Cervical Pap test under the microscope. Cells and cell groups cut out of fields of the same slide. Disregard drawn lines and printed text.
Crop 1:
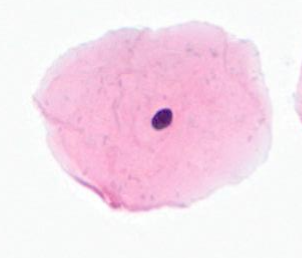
Superficial squamous cell(s). Category: normal cellular component.
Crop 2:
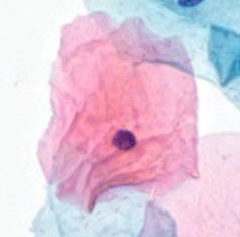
Superficial squamous cell(s). Category: normal cellular component.
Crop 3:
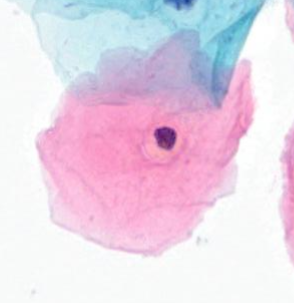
Seen here: superficial squamous cell(s) (category: normal cellular component).
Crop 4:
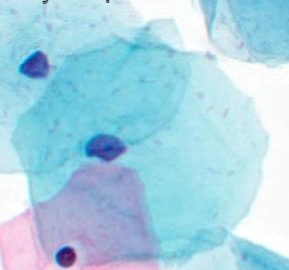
Read as intermediate squamous cell(s).
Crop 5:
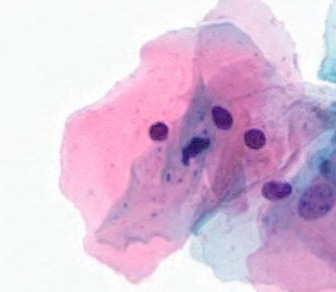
Superficial squamous cell(s). Category: normal cellular component.
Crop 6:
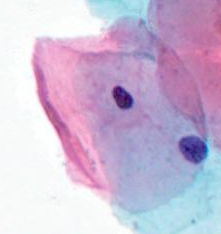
This shows superficial squamous cell(s).